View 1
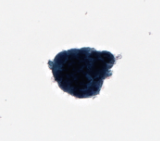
Papanicolaou-stained cervical cytology.
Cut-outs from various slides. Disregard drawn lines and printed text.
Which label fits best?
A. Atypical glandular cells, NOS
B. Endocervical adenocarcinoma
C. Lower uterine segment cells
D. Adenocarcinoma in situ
A. Atypical glandular cells, NOS
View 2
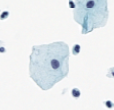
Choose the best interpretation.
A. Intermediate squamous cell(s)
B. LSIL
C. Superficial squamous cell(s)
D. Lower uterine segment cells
A. Intermediate squamous cell(s)
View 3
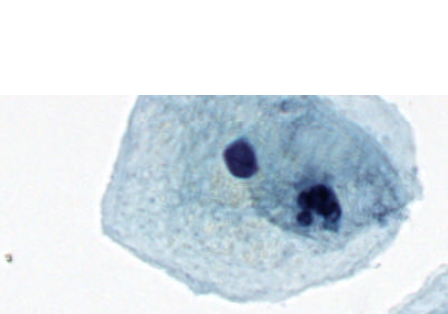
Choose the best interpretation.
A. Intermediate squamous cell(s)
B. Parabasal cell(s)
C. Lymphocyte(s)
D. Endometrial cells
A. Intermediate squamous cell(s)